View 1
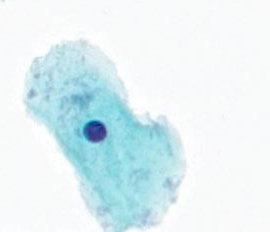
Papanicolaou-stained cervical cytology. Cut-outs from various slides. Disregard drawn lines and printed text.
Intermediate squamous cell(s).
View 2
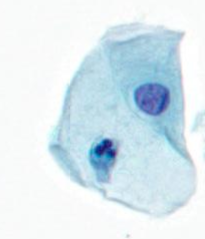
This shows intermediate squamous cell(s).
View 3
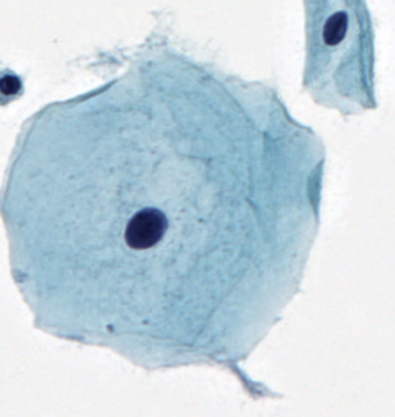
Interpretation: intermediate squamous cell(s).
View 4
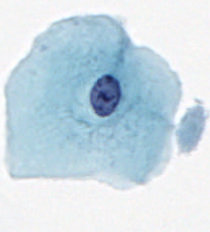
Interpretation: intermediate squamous cell(s).
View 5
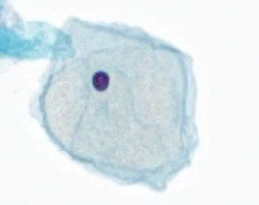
Interpretation: superficial squamous cell(s).